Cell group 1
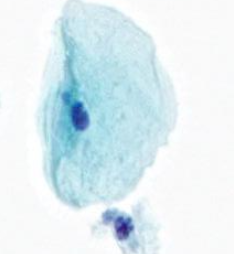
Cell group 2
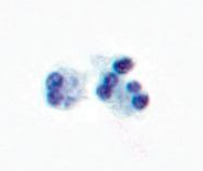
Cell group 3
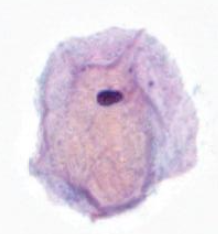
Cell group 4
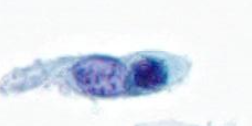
Gynecologic cytology (Pap test).
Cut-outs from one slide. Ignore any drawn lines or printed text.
Cell group 1: intermediate squamous cell(s)
Cell group 2: neutrophil(s)
Cell group 3: superficial squamous cell(s)
Cell group 4: high-grade squamous intraepithelial lesion (HSIL)